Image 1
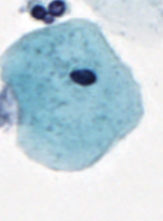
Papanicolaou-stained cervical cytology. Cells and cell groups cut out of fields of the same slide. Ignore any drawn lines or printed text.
Finding: superficial squamous cell(s)
Category: normal cellular component
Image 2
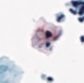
Finding: superficial squamous cell(s)
Category: normal cellular component
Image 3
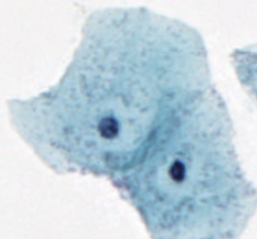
Finding: superficial squamous cell(s)
Category: normal cellular component
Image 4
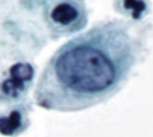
Finding: intermediate squamous cell(s)
Category: normal cellular component
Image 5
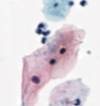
Finding: superficial squamous cell(s)
Category: normal cellular component
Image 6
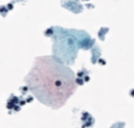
Finding: superficial squamous cell(s)
Category: normal cellular component